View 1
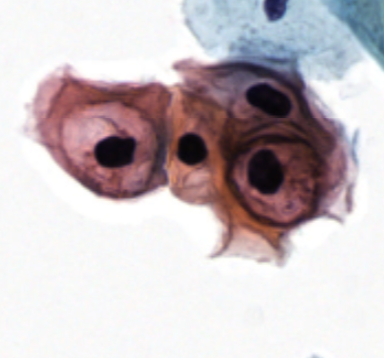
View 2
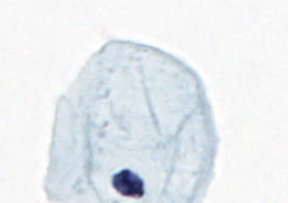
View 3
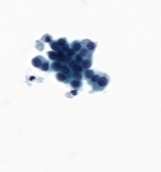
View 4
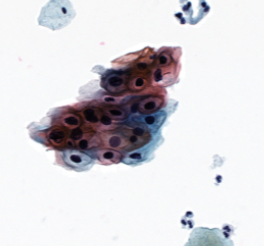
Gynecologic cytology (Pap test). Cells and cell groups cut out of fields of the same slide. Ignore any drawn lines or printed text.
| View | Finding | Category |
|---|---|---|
| 1 | low-grade squamous intraepithelial lesion (LSIL) | epithelial cell abnormality, squamous |
| 2 | intermediate squamous cell(s) | normal cellular component |
| 3 | squamous metaplasia | non-neoplastic finding |
| 4 | low-grade squamous intraepithelial lesion (LSIL) | epithelial cell abnormality, squamous |